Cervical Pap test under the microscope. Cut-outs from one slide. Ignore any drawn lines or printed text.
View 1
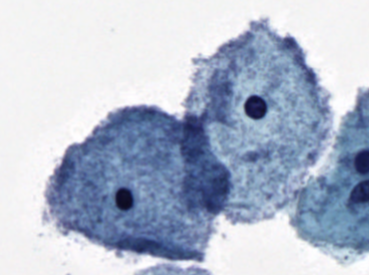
Finding: shift in flora suggestive of bacterial vaginosis
Category: organism
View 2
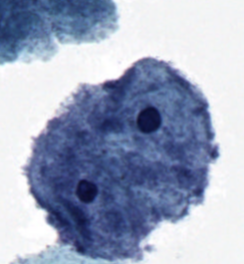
Finding: shift in flora suggestive of bacterial vaginosis
Category: organism
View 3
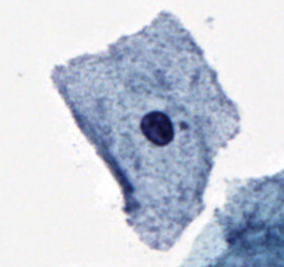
Finding: intermediate squamous cell(s)
Category: normal cellular component
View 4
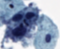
Finding: LSIL
Category: epithelial cell abnormality, squamous
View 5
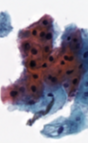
Finding: keratotic change
Category: non-neoplastic finding